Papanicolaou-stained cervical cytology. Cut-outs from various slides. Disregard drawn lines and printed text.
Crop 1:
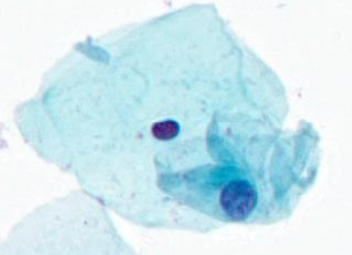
Superficial squamous cell(s).
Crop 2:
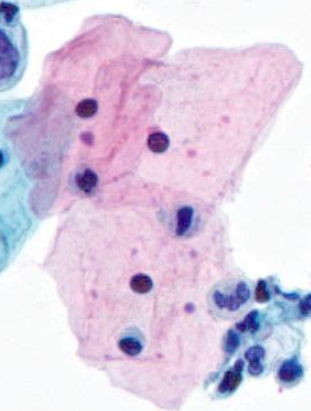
Superficial squamous cell(s). Category: normal cellular component.
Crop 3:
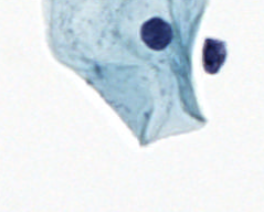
The finding here is superficial squamous cell(s).
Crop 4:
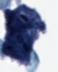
Gardnerella vaginalis (shift in flora suggestive of bacterial vaginosis).
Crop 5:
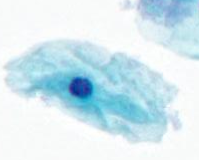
Seen here: intermediate squamous cell(s) (category: normal cellular component).